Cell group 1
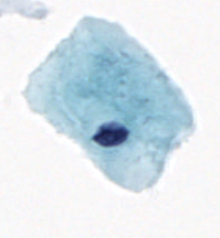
Pap test, light microscopy.
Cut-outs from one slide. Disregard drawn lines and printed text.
The finding here is intermediate squamous cell(s).
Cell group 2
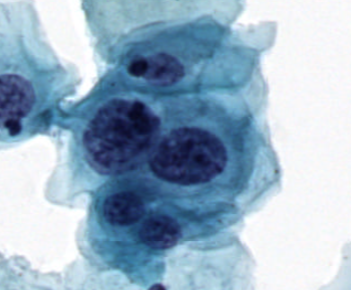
Read as LSIL.
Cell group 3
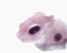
The finding here is atypical squamous cells of undetermined significance (ASC-US).
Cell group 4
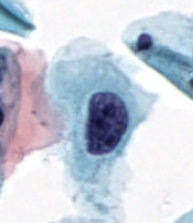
This shows LSIL.
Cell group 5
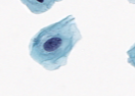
Seen here: atypical squamous cells of undetermined significance (ASC-US) (category: epithelial cell abnormality, squamous).
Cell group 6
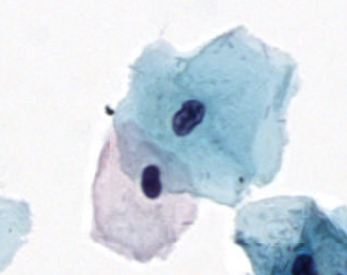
The finding here is intermediate squamous cell(s).